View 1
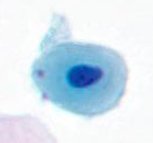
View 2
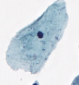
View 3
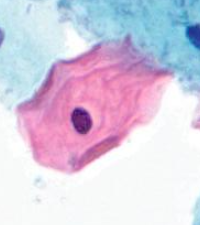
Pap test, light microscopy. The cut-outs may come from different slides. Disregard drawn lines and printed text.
View 1: squamous metaplasia
View 2: intermediate squamous cell(s)
View 3: superficial squamous cell(s)